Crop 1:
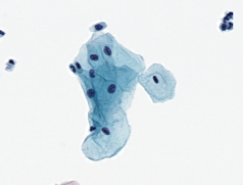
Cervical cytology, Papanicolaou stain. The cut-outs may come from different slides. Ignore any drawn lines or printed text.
This shows intermediate squamous cell(s).
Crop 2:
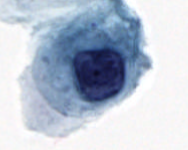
Seen here: LSIL (category: epithelial cell abnormality, squamous).
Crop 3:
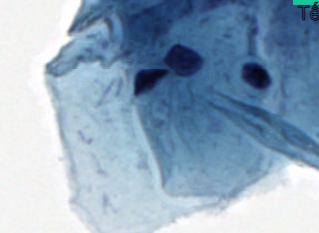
Read as intermediate squamous cell(s).
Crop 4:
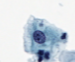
Squamous cell(s) with repair.
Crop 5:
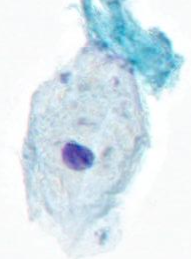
Read as intermediate squamous cell(s).
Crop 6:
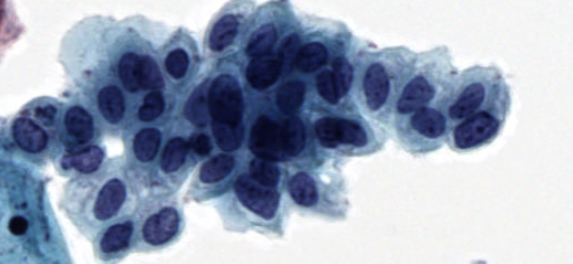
This shows HSIL.
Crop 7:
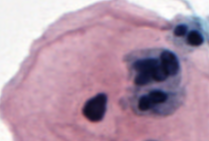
The finding here is superficial squamous cell(s).
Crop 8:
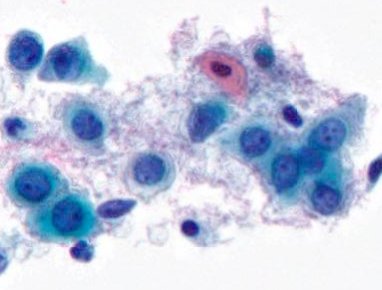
Read as HSIL.